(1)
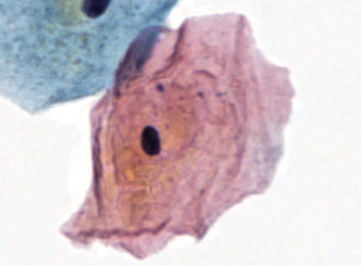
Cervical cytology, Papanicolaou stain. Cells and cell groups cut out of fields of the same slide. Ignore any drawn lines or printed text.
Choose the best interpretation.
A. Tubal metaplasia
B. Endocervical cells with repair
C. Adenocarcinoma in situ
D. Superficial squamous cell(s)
D. Superficial squamous cell(s)
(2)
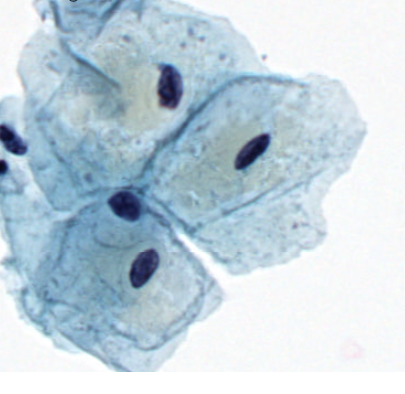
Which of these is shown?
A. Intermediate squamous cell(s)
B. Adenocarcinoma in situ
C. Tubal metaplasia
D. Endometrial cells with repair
A. Intermediate squamous cell(s)
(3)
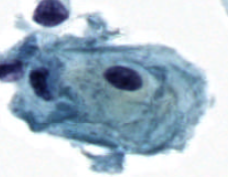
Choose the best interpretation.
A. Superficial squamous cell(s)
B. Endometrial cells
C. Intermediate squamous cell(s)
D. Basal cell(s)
C. Intermediate squamous cell(s)